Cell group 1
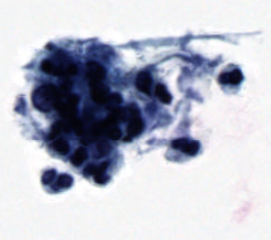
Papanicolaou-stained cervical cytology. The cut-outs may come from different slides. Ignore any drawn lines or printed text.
The finding here is polymorphonuclear neutrophil(s).
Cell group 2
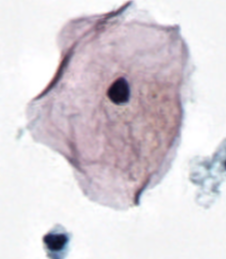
This shows superficial squamous cell(s).
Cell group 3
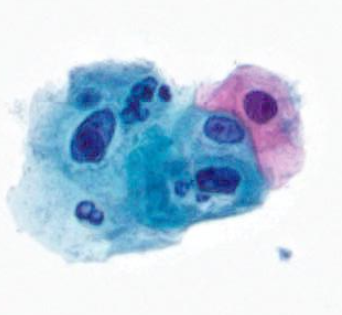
This shows LSIL.
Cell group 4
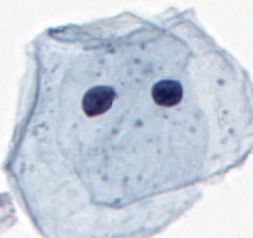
Intermediate squamous cell(s).
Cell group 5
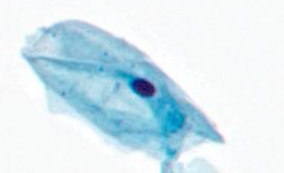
Superficial squamous cell(s).
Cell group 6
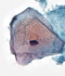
Read as superficial squamous cell(s).
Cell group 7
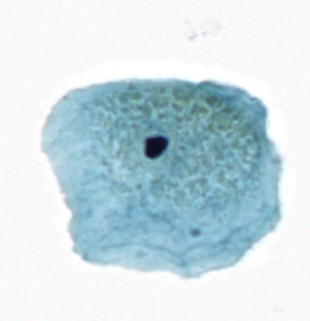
Interpretation: superficial squamous cell(s).
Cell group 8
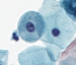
This shows squamous metaplasia.